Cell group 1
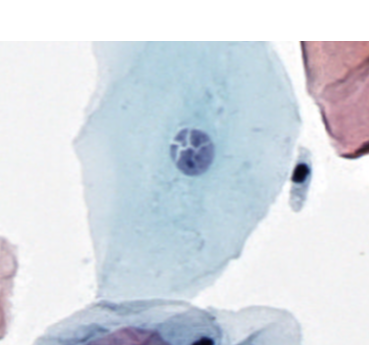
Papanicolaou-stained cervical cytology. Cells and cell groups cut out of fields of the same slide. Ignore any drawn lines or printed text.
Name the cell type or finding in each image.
The finding here is intermediate squamous cell(s).
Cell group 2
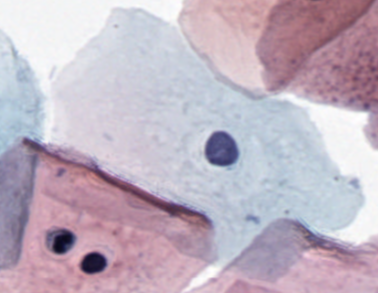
Intermediate squamous cell(s).
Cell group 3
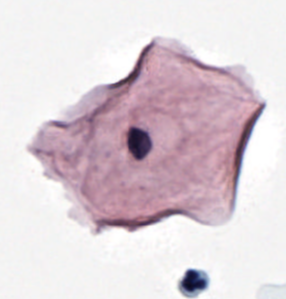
The finding here is superficial squamous cell(s).
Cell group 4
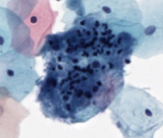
This shows Gardnerella vaginalis (shift in flora suggestive of bacterial vaginosis).
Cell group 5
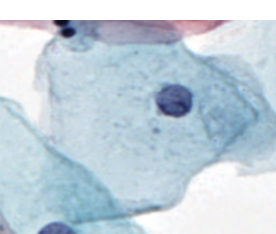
Read as intermediate squamous cell(s).